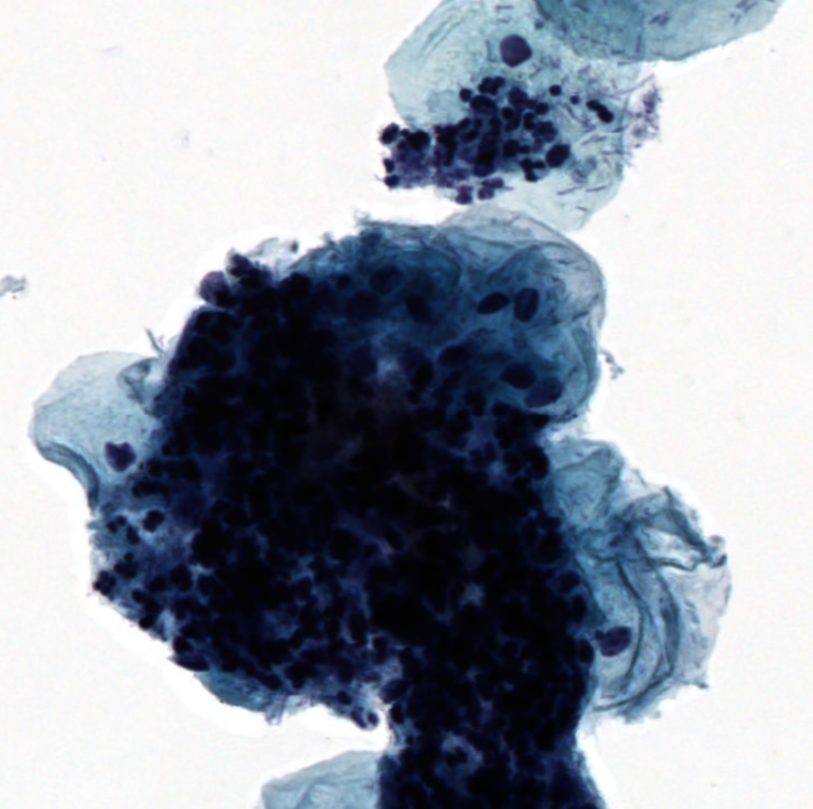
Papanicolaou-stained cervical cytology.
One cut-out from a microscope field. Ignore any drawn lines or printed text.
This shows polymorphonuclear neutrophil(s).